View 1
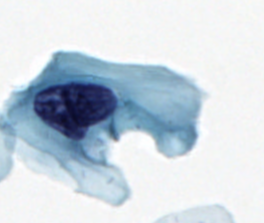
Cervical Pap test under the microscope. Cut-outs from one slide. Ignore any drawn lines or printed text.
Interpretation: low-grade squamous intraepithelial lesion (LSIL).
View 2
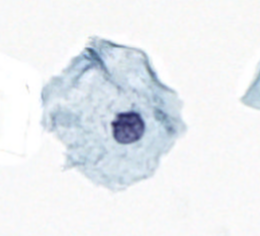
Interpretation: intermediate squamous cell(s).
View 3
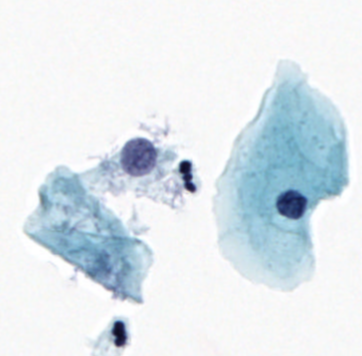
Seen here: intermediate squamous cell(s) (category: normal cellular component).
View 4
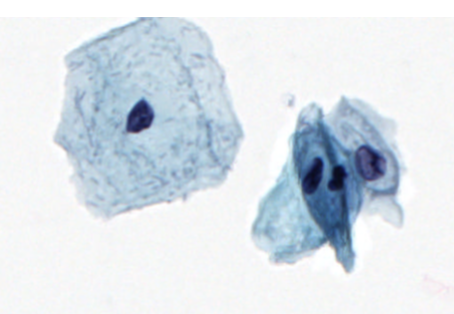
Read as intermediate squamous cell(s).
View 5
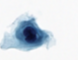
Interpretation: atypical squamous cells of undetermined significance (ASC-US).
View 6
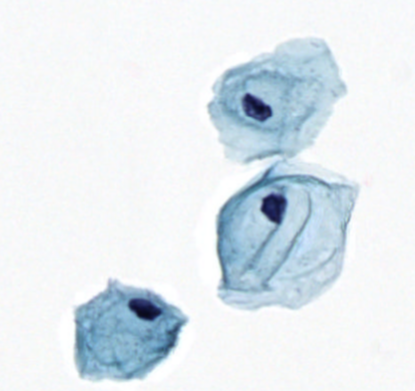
Superficial squamous cell(s). Category: normal cellular component.
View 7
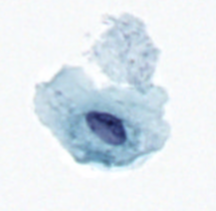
Seen here: intermediate squamous cell(s) (category: normal cellular component).
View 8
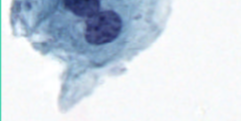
Intermediate squamous cell(s). Category: normal cellular component.